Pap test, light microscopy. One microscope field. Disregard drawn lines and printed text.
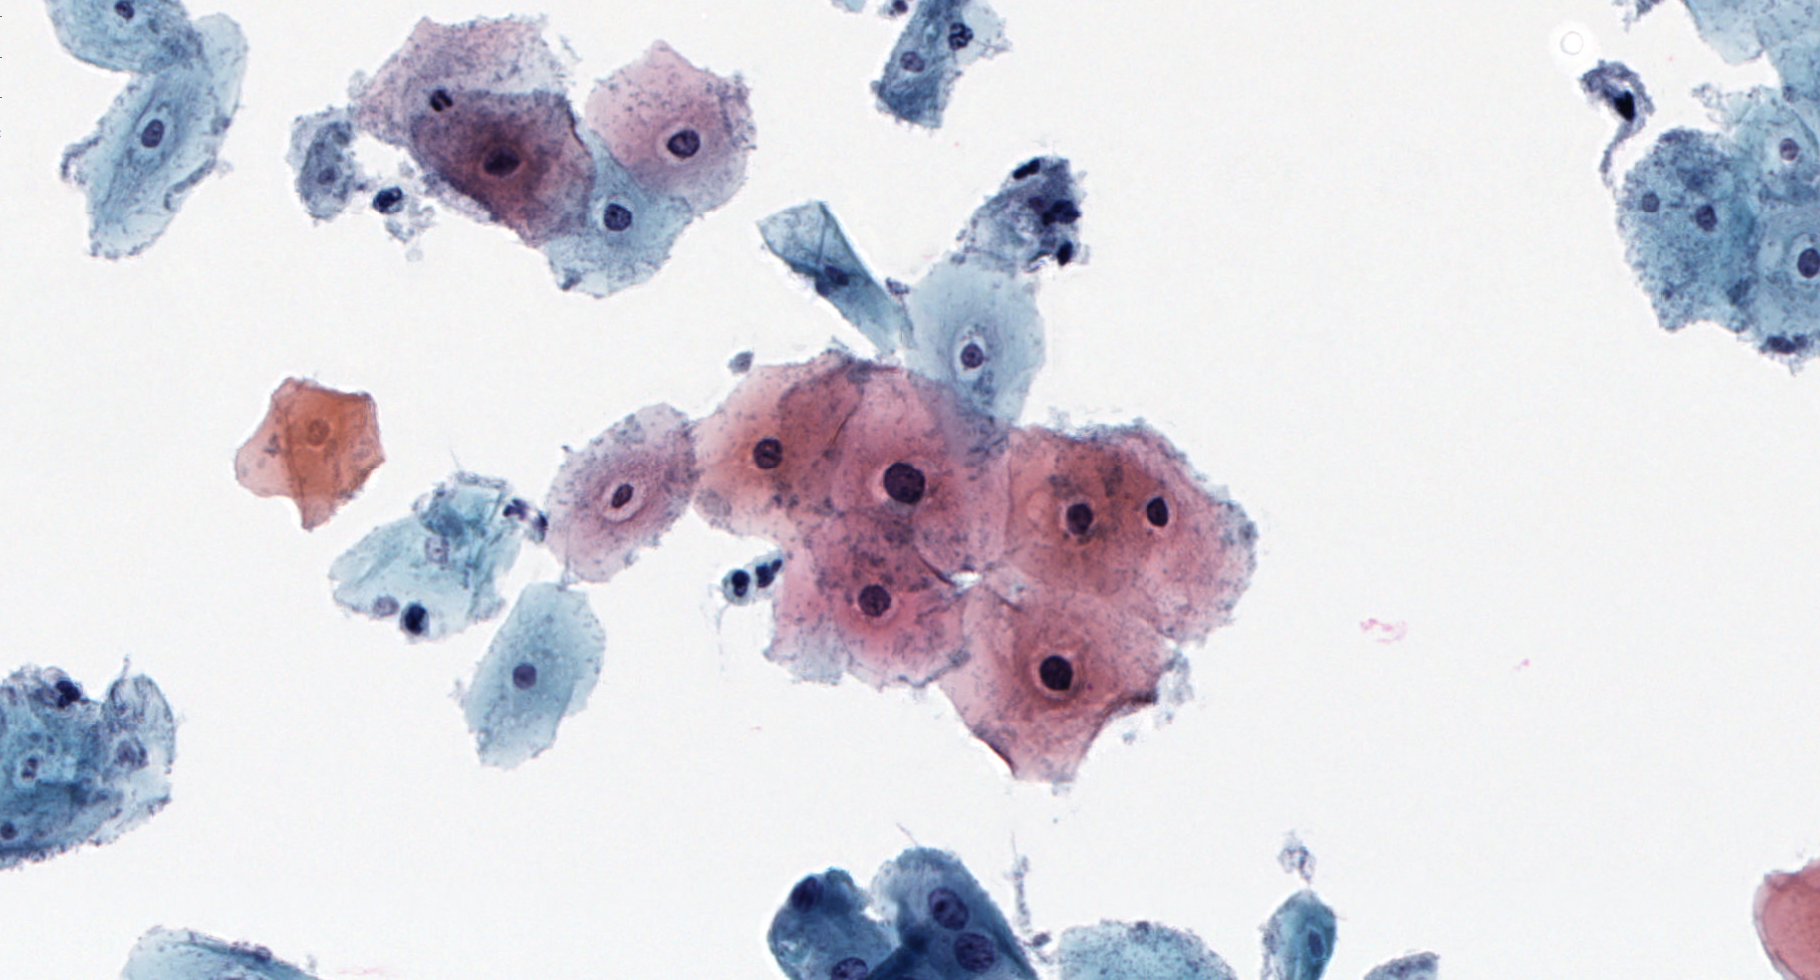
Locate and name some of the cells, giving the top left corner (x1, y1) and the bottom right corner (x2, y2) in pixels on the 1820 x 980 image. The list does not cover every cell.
Squamous cell(s) with a perinuclear halo at x1=13, y1=0, x2=355, y2=275
Trichomonas vaginalis at x1=676, y1=299, x2=810, y2=419